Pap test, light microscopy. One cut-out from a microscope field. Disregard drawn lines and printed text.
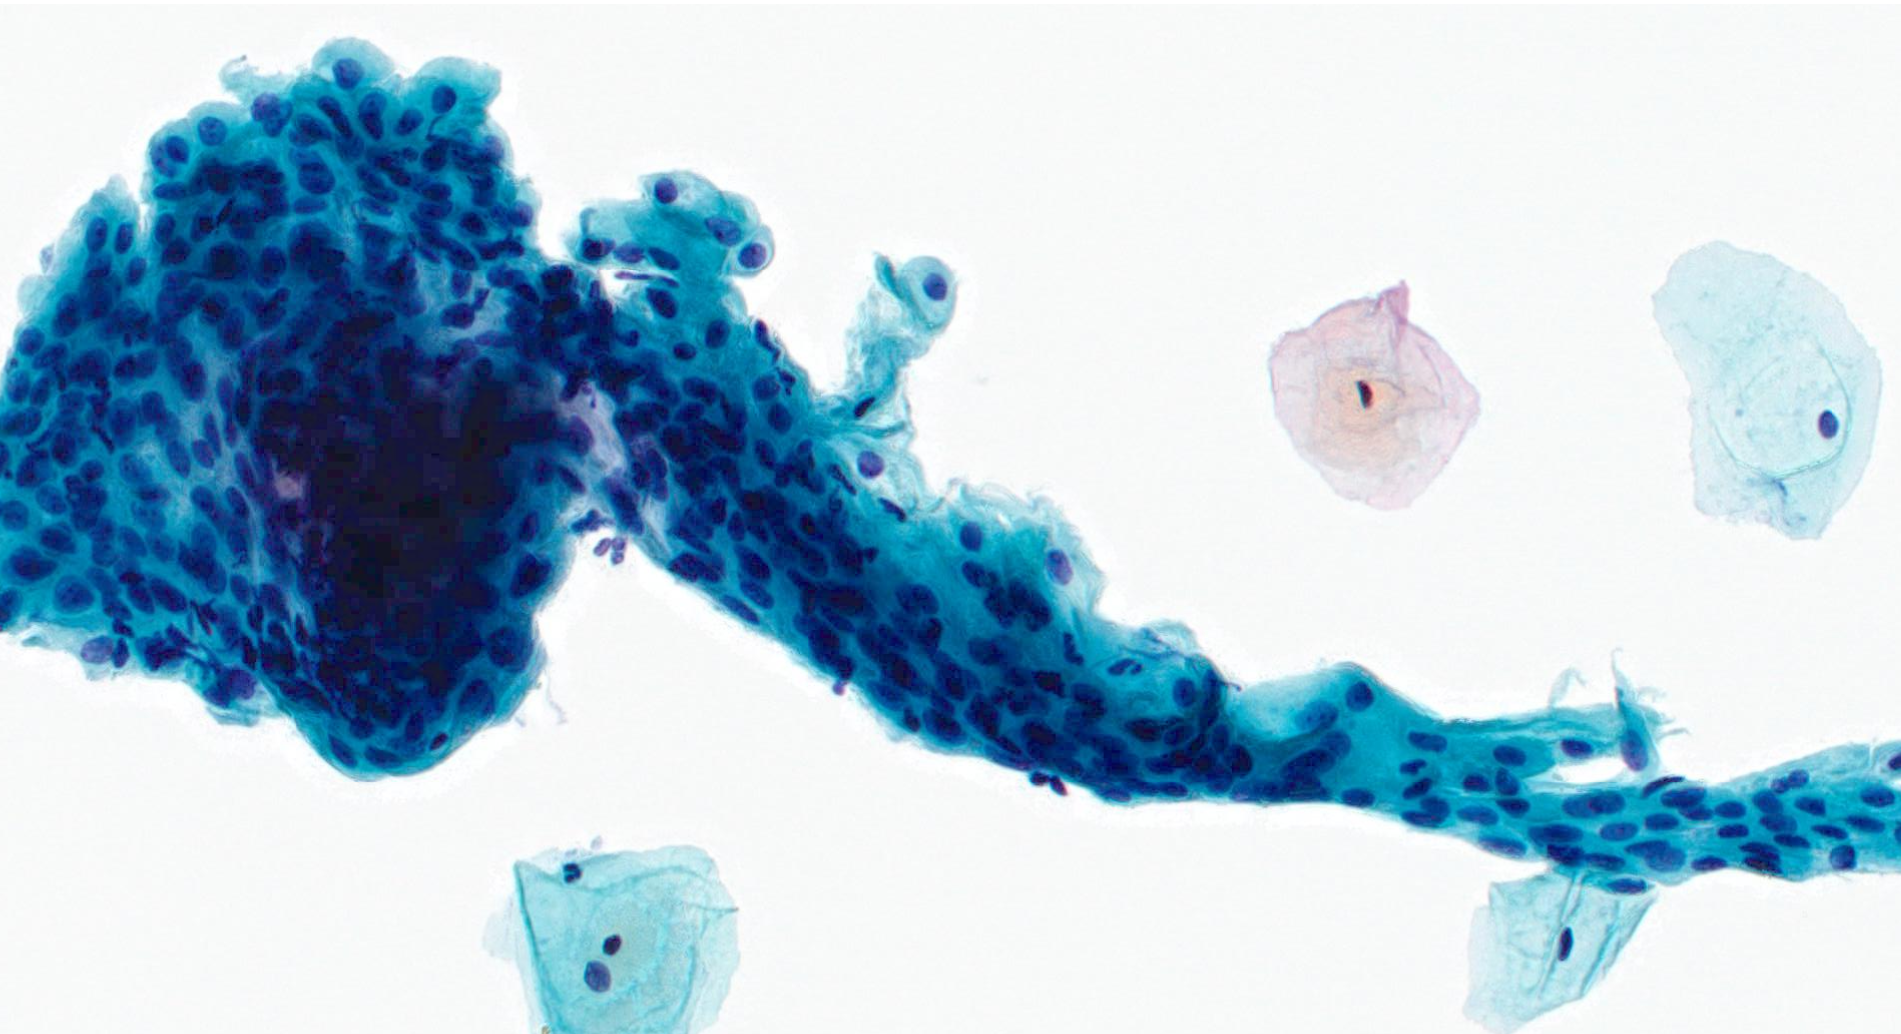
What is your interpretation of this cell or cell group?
Interpretation: squamous metaplasia.